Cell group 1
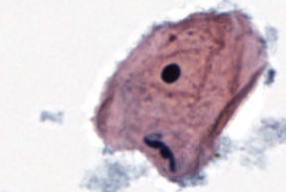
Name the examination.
Cervical Pap test under the microscope.
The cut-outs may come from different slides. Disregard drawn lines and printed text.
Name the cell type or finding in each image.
Superficial squamous cell(s).
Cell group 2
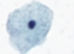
The finding here is superficial squamous cell(s).
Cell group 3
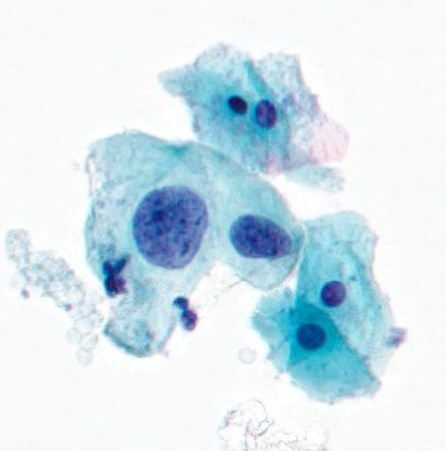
This shows low-grade squamous intraepithelial lesion (LSIL).
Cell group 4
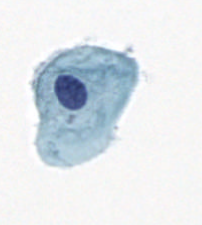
Interpretation: intermediate squamous cell(s).
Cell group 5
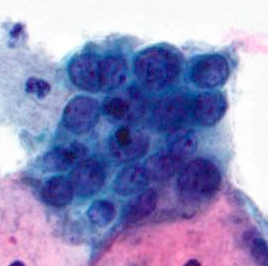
Seen here: endocervical cell(s) (category: normal cellular component).
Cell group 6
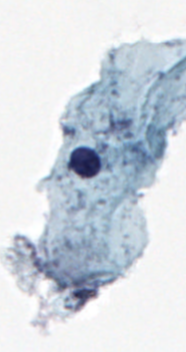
Seen here: intermediate squamous cell(s) (category: normal cellular component).